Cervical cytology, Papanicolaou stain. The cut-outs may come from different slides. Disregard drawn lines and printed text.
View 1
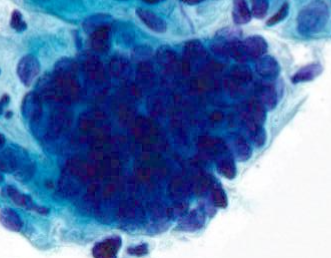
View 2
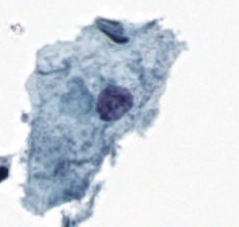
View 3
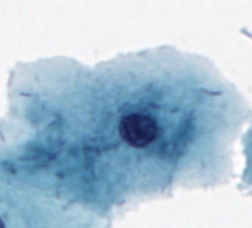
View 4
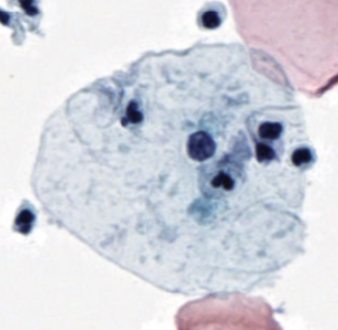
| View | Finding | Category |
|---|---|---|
| 1 | endocervical cell(s) | normal cellular component |
| 2 | intermediate squamous cell(s) | normal cellular component |
| 3 | intermediate squamous cell(s) | normal cellular component |
| 4 | intermediate squamous cell(s) | normal cellular component |